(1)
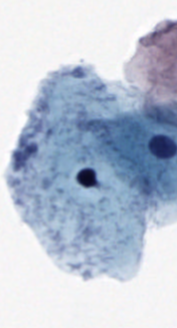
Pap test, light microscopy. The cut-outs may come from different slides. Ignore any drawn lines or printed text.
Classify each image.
Seen here: superficial squamous cell(s) (category: normal cellular component).
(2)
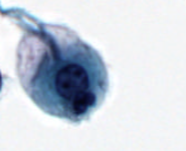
Squamous metaplasia. Category: non-neoplastic finding.
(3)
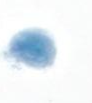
Trichomonas vaginalis. Category: organism.
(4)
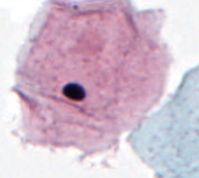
This shows superficial squamous cell(s).
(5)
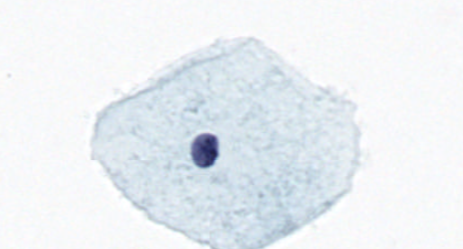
Intermediate squamous cell(s).
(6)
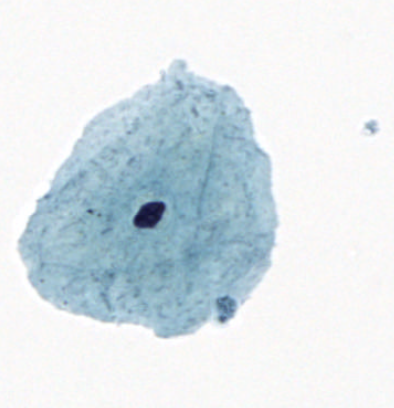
This shows superficial squamous cell(s).
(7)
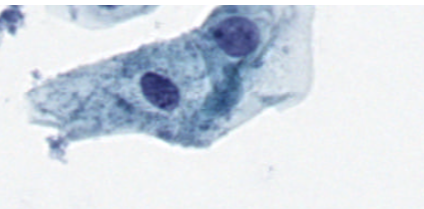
This shows intermediate squamous cell(s).
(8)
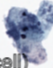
The finding here is Gardnerella vaginalis (shift in flora suggestive of bacterial vaginosis).